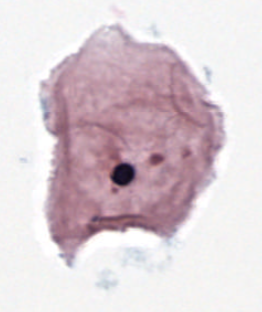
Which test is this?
Pap test, light microscopy.
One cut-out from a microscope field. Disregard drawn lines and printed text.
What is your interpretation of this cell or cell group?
The finding here is superficial squamous cell(s).